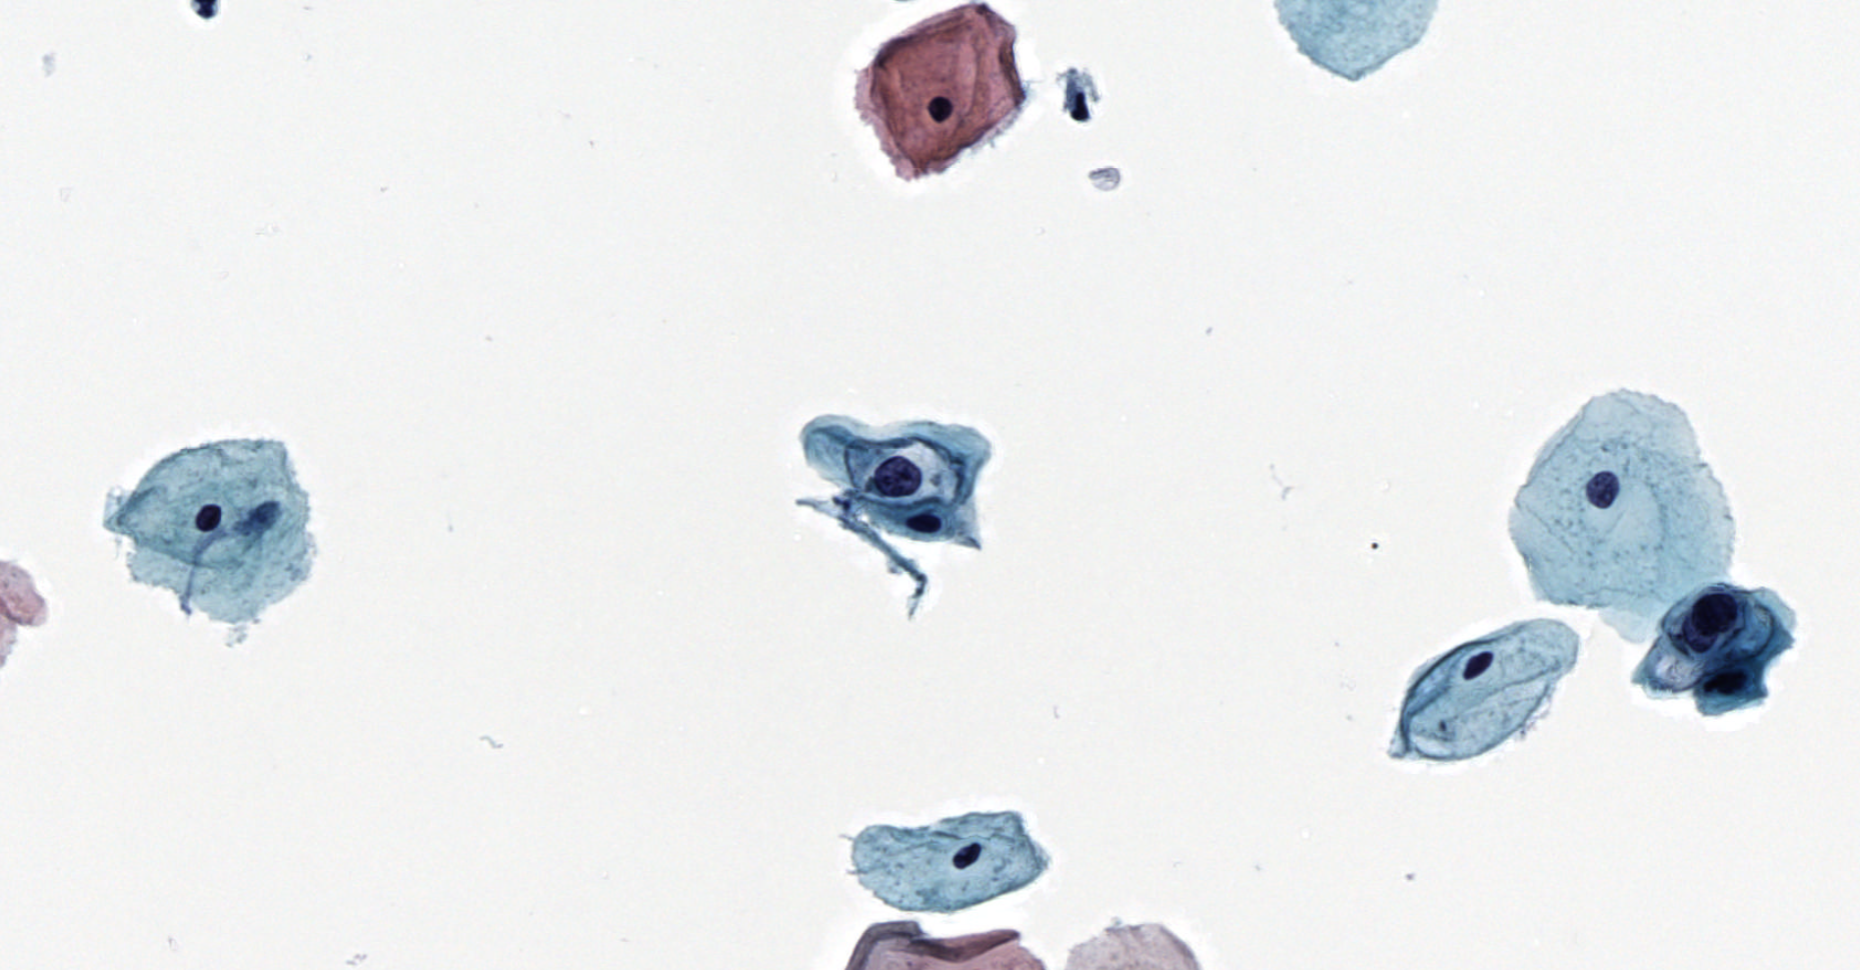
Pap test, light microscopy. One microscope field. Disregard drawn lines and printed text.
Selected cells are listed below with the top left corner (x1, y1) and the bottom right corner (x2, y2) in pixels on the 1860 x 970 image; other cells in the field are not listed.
Intermediate squamous cell(s) at x1=54, y1=422, x2=352, y2=643
LSIL at x1=750, y1=374, x2=1029, y2=595
Intermediate squamous cell(s) at x1=827, y1=794, x2=1078, y2=927
Intermediate squamous cell(s) at x1=1392, y1=604, x2=1610, y2=767
Intermediate squamous cell(s) at x1=1501, y1=375, x2=1727, y2=632